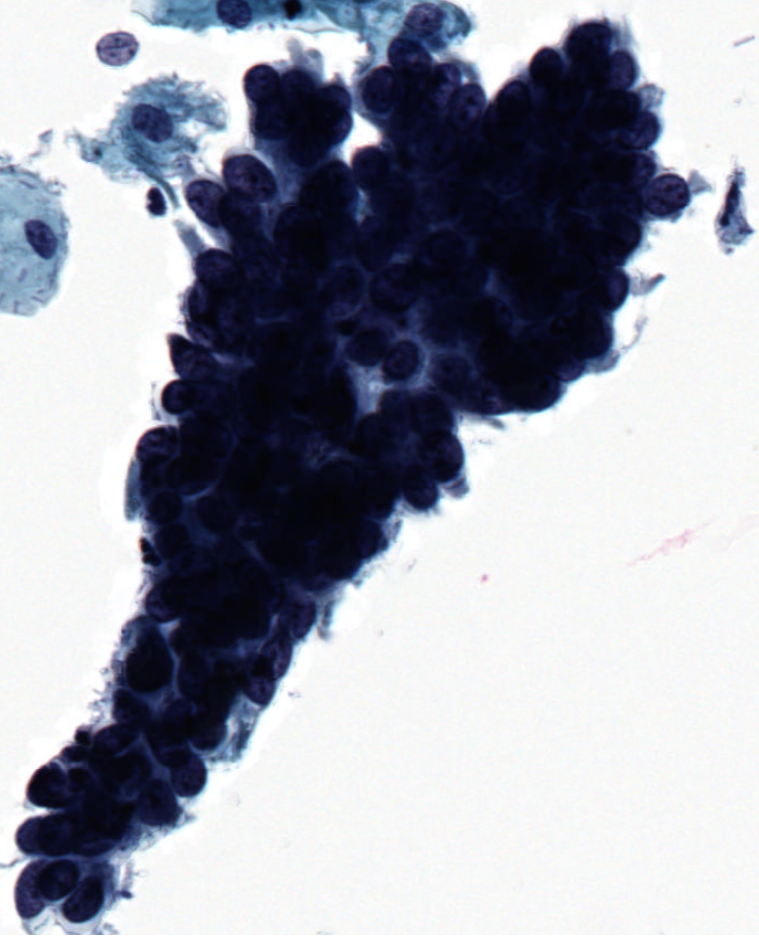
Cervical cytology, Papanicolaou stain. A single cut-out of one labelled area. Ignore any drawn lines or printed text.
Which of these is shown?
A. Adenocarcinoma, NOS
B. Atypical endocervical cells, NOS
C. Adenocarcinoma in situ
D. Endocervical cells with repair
A. Adenocarcinoma, NOS